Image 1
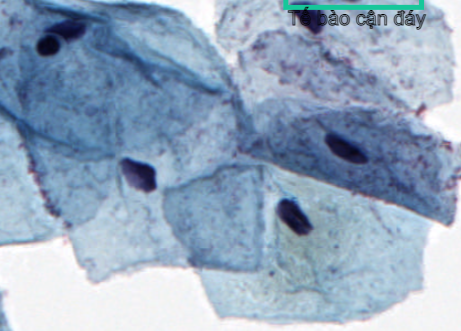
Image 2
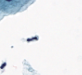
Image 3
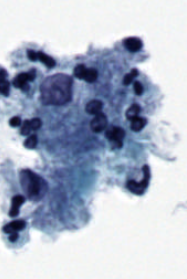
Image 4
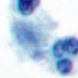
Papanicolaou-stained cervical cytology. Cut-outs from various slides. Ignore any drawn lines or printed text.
Image 1: superficial squamous cell(s)
Image 2: polymorphonuclear neutrophil(s)
Image 3: polymorphonuclear neutrophil(s)
Image 4: Trichomonas vaginalis